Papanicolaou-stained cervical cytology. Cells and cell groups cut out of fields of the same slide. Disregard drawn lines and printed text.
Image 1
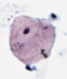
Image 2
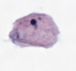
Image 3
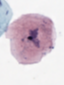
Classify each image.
Image 1: superficial squamous cell(s)
Image 2: superficial squamous cell(s)
Image 3: superficial squamous cell(s)